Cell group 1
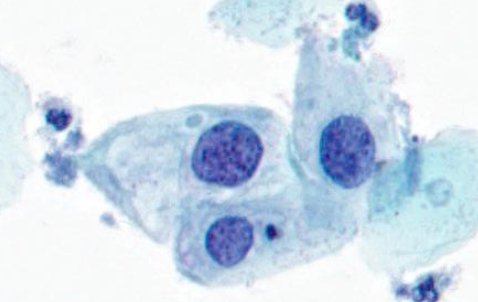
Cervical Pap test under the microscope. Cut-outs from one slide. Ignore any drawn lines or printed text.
Low-grade squamous intraepithelial lesion (LSIL). Category: epithelial cell abnormality, squamous.
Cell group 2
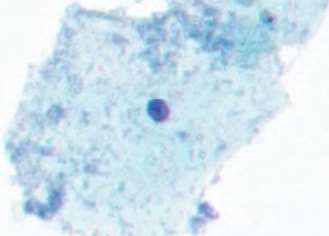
Interpretation: Gardnerella vaginalis.
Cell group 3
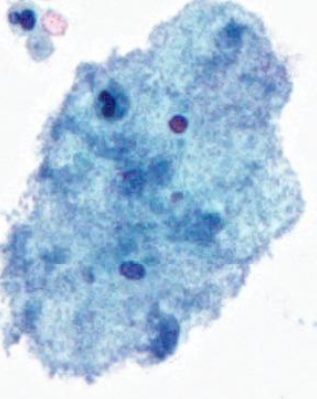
Interpretation: Gardnerella vaginalis.
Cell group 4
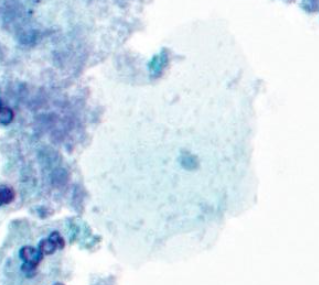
Interpretation: Gardnerella vaginalis.